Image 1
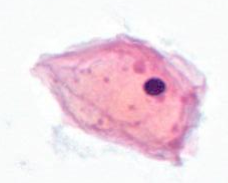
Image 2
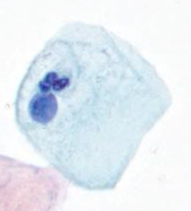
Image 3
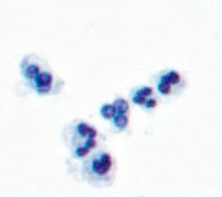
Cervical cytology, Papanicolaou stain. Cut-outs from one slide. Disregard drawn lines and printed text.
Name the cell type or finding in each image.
Image 1: superficial squamous cell(s)
Image 2: intermediate squamous cell(s)
Image 3: neutrophil(s)